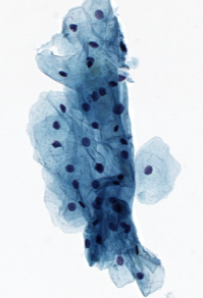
Cervical cytology, Papanicolaou stain.
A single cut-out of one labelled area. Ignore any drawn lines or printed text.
Finding: intermediate squamous cell(s)
Category: normal cellular component